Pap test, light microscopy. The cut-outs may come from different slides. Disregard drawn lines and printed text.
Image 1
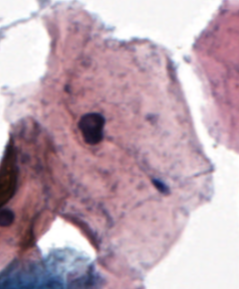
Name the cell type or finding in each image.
This shows superficial squamous cell(s).
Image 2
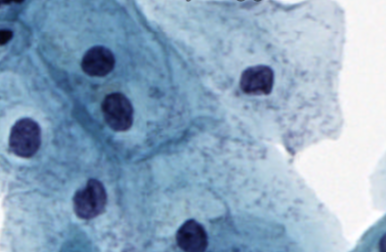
The finding here is intermediate squamous cell(s).
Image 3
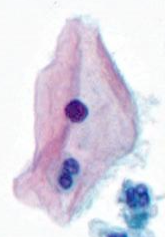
Interpretation: superficial squamous cell(s).
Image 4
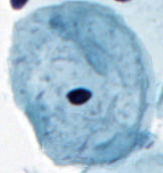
This shows superficial squamous cell(s).
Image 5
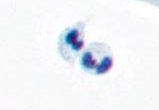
Neutrophil(s).